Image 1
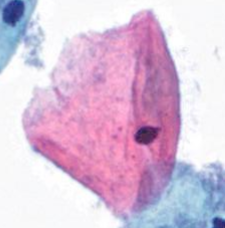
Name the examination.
Pap test, light microscopy.
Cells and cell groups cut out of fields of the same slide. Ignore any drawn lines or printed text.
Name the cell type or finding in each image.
Read as superficial squamous cell(s).
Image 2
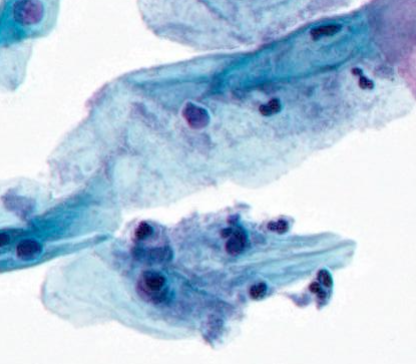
This shows shift in flora suggestive of bacterial vaginosis.
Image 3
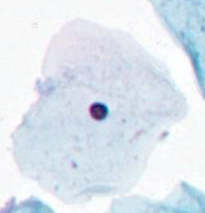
Interpretation: superficial squamous cell(s).
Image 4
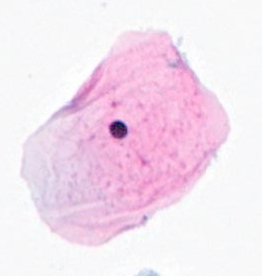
Seen here: superficial squamous cell(s) (category: normal cellular component).